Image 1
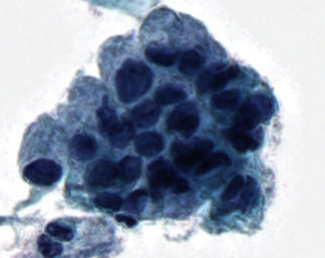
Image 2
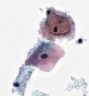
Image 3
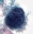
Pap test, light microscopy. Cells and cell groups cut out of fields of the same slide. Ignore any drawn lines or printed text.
Image 1: endocervical cell(s)
Image 2: superficial squamous cell(s)
Image 3: HSV-infected cell(s)